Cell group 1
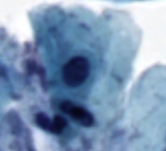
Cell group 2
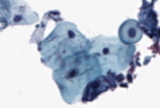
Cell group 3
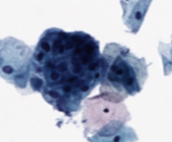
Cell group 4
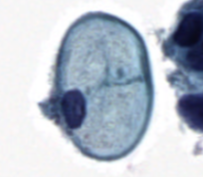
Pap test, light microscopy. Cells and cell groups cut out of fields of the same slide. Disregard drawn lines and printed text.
Cell group 1: intermediate squamous cell(s)
Cell group 2: intermediate squamous cell(s)
Cell group 3: low-grade squamous intraepithelial lesion (LSIL)
Cell group 4: ASC-US